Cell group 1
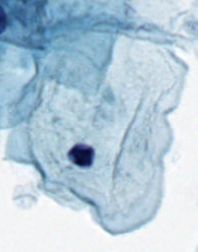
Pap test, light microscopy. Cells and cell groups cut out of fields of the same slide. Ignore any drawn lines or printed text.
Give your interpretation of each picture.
This shows superficial squamous cell(s).
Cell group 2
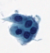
The finding here is squamous metaplasia.
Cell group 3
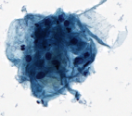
Squamous cell(s) with repair. Category: non-neoplastic finding.
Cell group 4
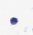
Read as lymphocyte(s).